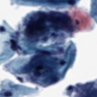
Pap test, light microscopy.
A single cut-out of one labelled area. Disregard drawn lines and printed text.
Read as Gardnerella vaginalis.